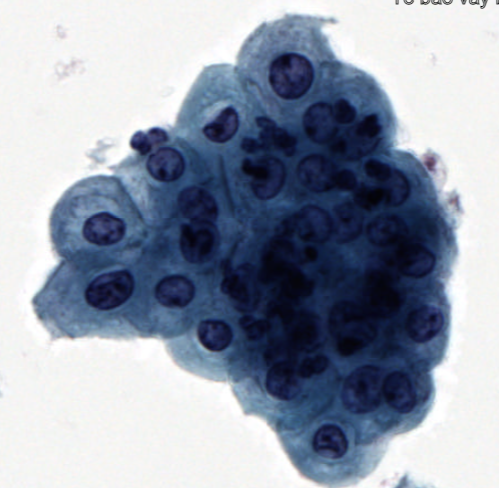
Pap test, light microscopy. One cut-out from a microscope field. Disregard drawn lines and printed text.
Interpretation: squamous metaplasia.